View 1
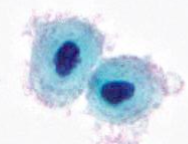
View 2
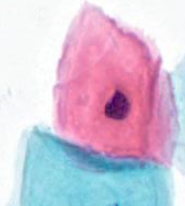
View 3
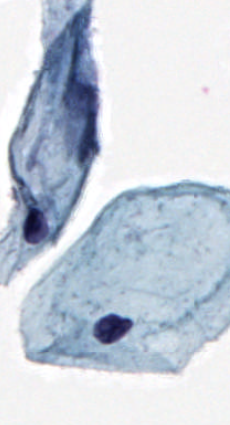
Papanicolaou-stained cervical cytology.
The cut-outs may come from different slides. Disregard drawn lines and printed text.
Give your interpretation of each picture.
View 1: LSIL
View 2: superficial squamous cell(s)
View 3: intermediate squamous cell(s)